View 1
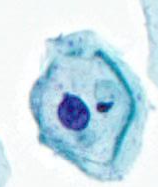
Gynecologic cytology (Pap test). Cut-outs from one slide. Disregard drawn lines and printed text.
{"finding": "LSIL", "category": "epithelial cell abnormality, squamous"}
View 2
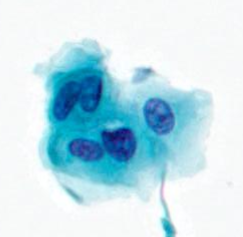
{"finding": "squamous metaplasia", "category": "non-neoplastic finding"}
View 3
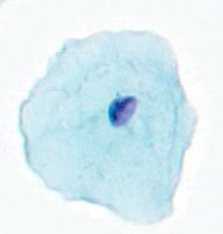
{"finding": "intermediate squamous cell(s)", "category": "normal cellular component"}
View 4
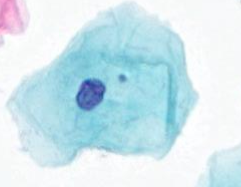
{"finding": "intermediate squamous cell(s)", "category": "normal cellular component"}
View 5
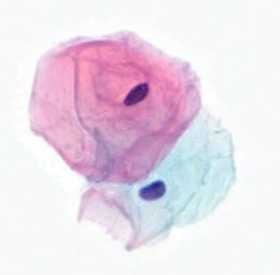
{"finding": "superficial squamous cell(s)", "category": "normal cellular component"}